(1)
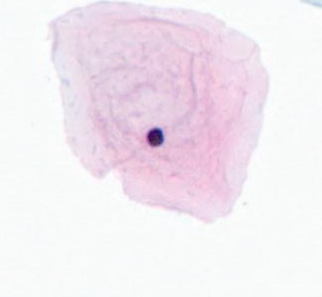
Papanicolaou-stained cervical cytology.
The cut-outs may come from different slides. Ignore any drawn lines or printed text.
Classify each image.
Seen here: superficial squamous cell(s) (category: normal cellular component).
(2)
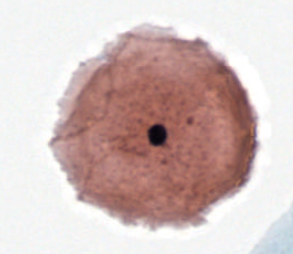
This shows superficial squamous cell(s).
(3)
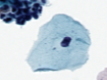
Seen here: intermediate squamous cell(s) (category: normal cellular component).
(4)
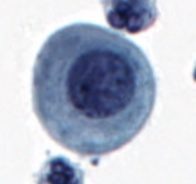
This shows atypical squamous cells of undetermined significance (ASC-US).
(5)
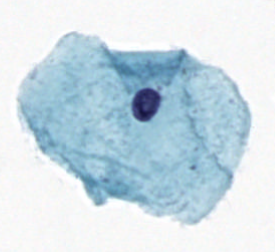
This shows intermediate squamous cell(s).